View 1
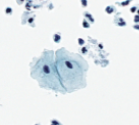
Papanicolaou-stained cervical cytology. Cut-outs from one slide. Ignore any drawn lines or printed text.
Interpretation: intermediate squamous cell(s).
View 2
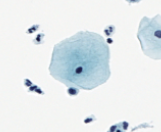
Superficial squamous cell(s).
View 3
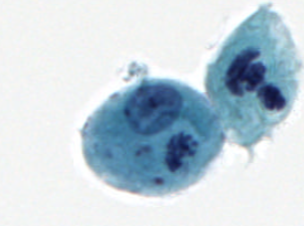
This shows squamous metaplasia.
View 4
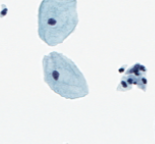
Read as intermediate squamous cell(s).
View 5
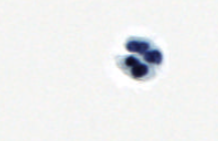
Interpretation: neutrophil(s).
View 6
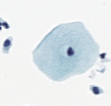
Superficial squamous cell(s). Category: normal cellular component.
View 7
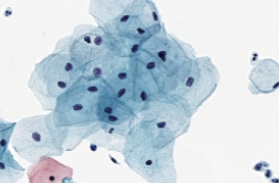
Interpretation: intermediate squamous cell(s).
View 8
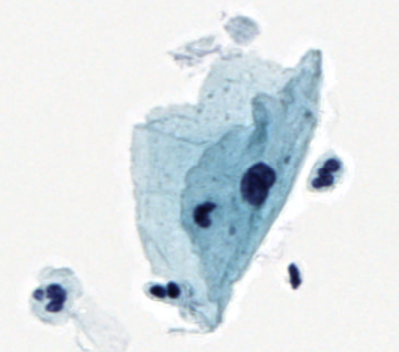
Read as intermediate squamous cell(s).